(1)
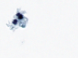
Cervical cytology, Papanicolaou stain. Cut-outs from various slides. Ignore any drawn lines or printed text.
Finding: neutrophil(s)
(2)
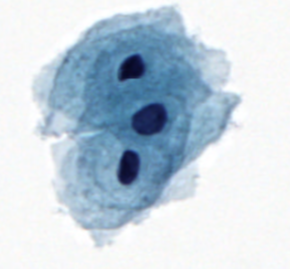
Finding: intermediate squamous cell(s)
Category: normal cellular component
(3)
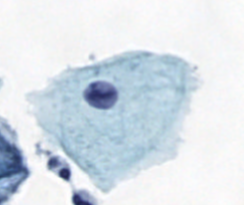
Finding: intermediate squamous cell(s)
Category: normal cellular component
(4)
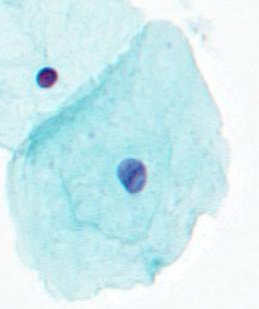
Finding: intermediate squamous cell(s)
Category: normal cellular component
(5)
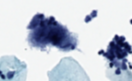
Finding: bacteria morphologically consistent with Actinomyces spp.
Category: organism